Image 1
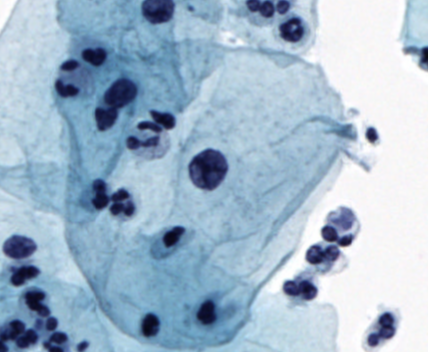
Cervical cytology, Papanicolaou stain.
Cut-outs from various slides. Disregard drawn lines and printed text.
Finding: intermediate squamous cell(s)
Category: normal cellular component
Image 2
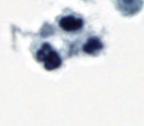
Finding: neutrophil(s)
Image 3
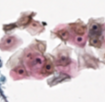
Finding: superficial squamous cell(s)
Category: normal cellular component
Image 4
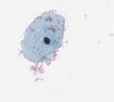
Finding: intermediate squamous cell(s)
Category: normal cellular component